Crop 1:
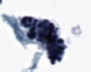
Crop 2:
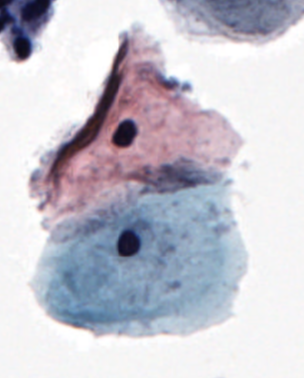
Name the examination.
Pap test, light microscopy.
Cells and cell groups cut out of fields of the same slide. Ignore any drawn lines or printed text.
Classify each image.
Crop 1: endocervical glandular cell(s)
Crop 2: superficial squamous cell(s)